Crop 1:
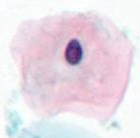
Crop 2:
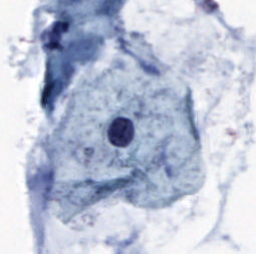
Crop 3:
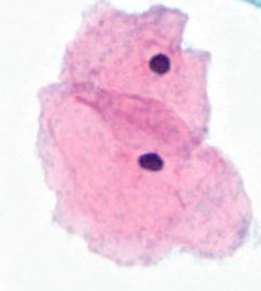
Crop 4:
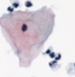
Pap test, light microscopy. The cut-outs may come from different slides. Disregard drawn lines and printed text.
Crop 1: superficial squamous cell(s)
Crop 2: intermediate squamous cell(s)
Crop 3: superficial squamous cell(s)
Crop 4: superficial squamous cell(s)